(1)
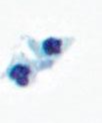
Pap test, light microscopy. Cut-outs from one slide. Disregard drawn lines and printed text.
Read as polymorphonuclear neutrophil(s).
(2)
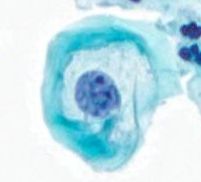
Seen here: low-grade squamous intraepithelial lesion (LSIL) (category: epithelial cell abnormality, squamous).
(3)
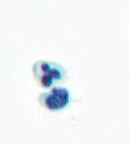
Polymorphonuclear neutrophil(s).
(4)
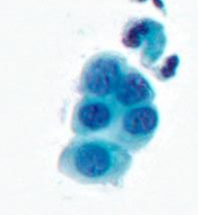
This shows squamous metaplasia.